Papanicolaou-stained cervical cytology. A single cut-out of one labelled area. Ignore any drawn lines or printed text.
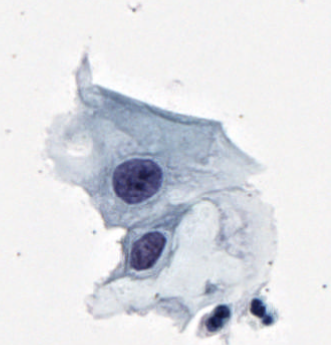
{"finding": "ASC-US", "category": "epithelial cell abnormality, squamous"}